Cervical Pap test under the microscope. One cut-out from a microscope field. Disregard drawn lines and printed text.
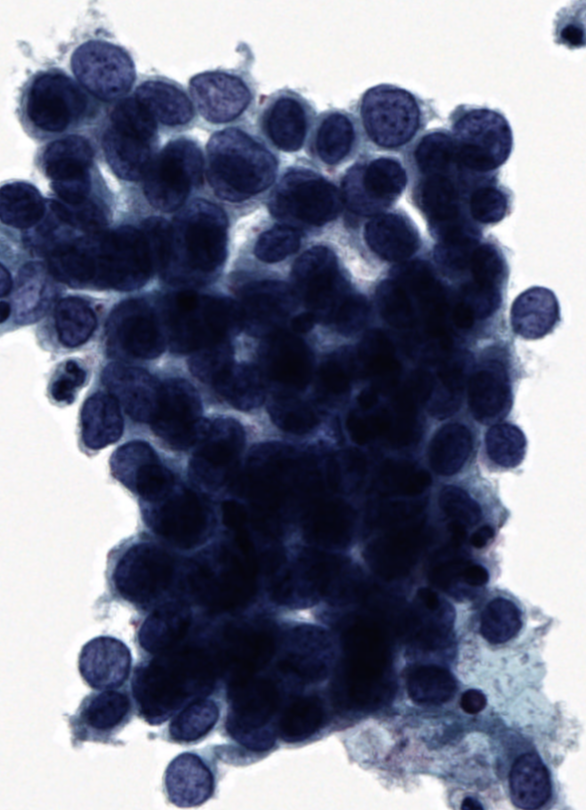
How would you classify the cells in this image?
Endometrial cells.